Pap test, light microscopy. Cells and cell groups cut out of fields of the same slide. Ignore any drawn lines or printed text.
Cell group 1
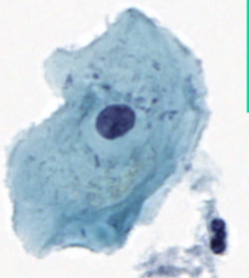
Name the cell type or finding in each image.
Seen here: intermediate squamous cell(s) (category: normal cellular component).
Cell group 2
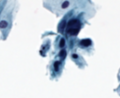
Interpretation: atypical squamous cells, cannot exclude HSIL (ASC-H).